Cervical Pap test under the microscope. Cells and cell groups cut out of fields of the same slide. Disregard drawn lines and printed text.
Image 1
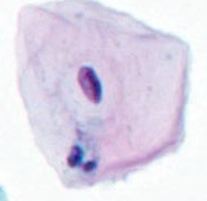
The finding here is superficial squamous cell(s).
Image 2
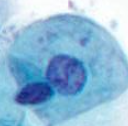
The finding here is squamous metaplasia.
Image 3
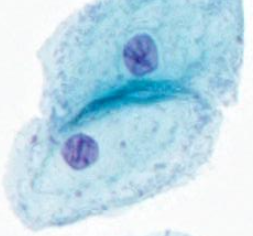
Read as Gardnerella vaginalis (shift in flora suggestive of bacterial vaginosis).
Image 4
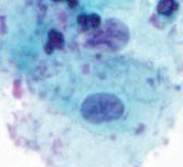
Seen here: Gardnerella vaginalis (shift in flora suggestive of bacterial vaginosis) (category: organism).
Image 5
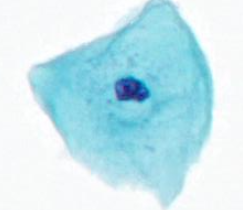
Seen here: superficial squamous cell(s) (category: normal cellular component).
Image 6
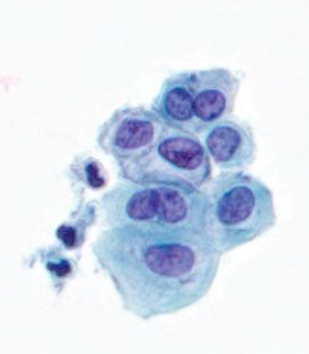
HSIL.
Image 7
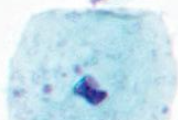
This shows superficial squamous cell(s).
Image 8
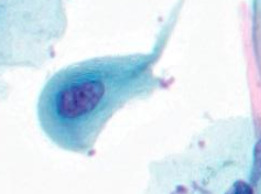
The finding here is atypical squamous cells of undetermined significance (ASC-US).